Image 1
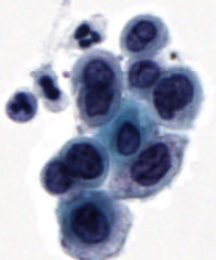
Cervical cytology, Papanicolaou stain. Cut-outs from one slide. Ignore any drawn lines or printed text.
HSIL.
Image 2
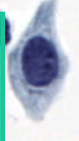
The finding here is keratotic change.